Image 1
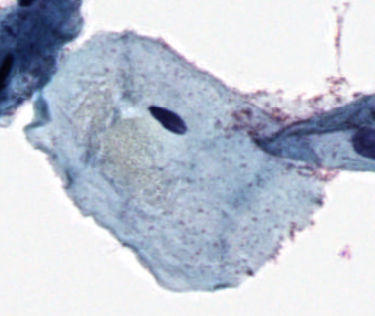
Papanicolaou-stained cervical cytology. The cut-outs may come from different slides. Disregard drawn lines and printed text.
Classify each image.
Superficial squamous cell(s). Category: normal cellular component.
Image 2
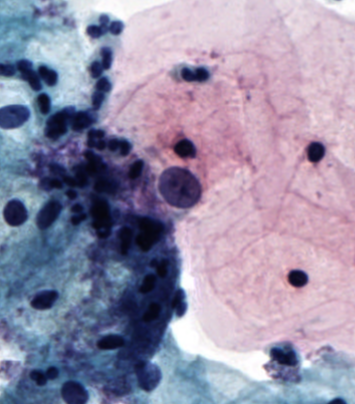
Seen here: intermediate squamous cell(s) (category: normal cellular component).
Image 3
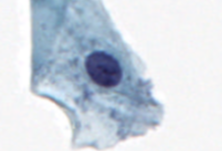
The finding here is intermediate squamous cell(s).